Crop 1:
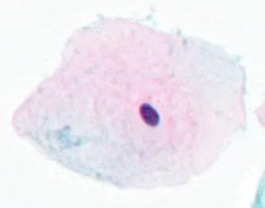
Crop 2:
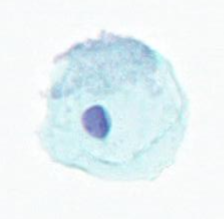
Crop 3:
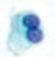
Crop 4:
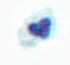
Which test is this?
Papanicolaou-stained cervical cytology.
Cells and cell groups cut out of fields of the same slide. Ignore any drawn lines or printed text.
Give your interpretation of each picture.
Crop 1: superficial squamous cell(s)
Crop 2: intermediate squamous cell(s)
Crop 3: polymorphonuclear neutrophil(s)
Crop 4: polymorphonuclear neutrophil(s)